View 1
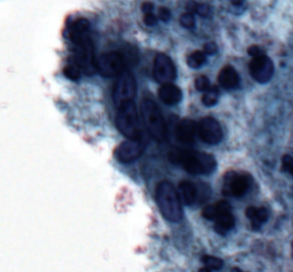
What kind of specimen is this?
Gynecologic cytology (Pap test).
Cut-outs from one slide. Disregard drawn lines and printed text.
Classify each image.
This shows atypical endometrial cells, not otherwise specified.
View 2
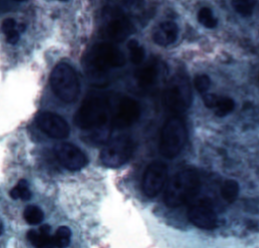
The finding here is atypical endometrial cells, not otherwise specified.
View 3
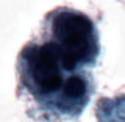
Interpretation: atypical glandular cells, not otherwise specified (AGC-NOS).
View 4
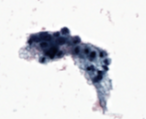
The finding here is squamous cell(s) with repair.
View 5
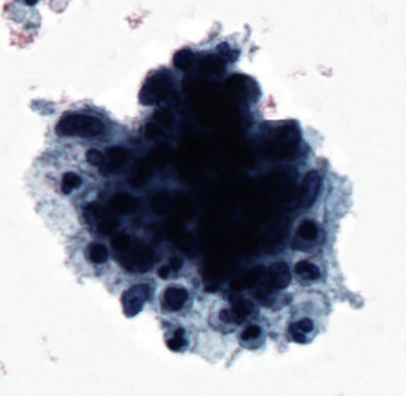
The finding here is polymorphonuclear neutrophil(s).
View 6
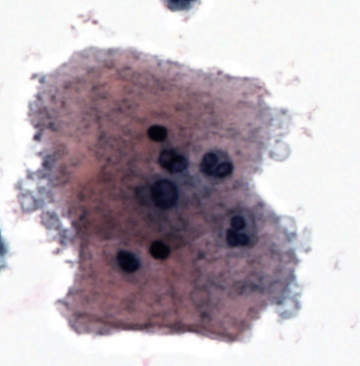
Seen here: superficial squamous cell(s) (category: normal cellular component).